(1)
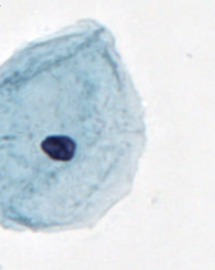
Gynecologic cytology (Pap test).
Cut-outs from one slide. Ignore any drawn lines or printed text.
{"finding": "superficial squamous cell(s)", "category": "normal cellular component"}
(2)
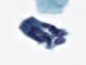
{"finding": "endocervical cell(s)", "category": "normal cellular component"}
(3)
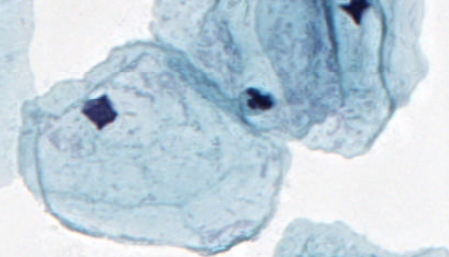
{"finding": "superficial squamous cell(s)", "category": "normal cellular component"}
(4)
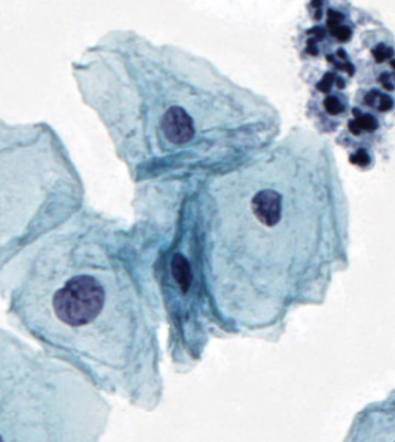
{"finding": "intermediate squamous cell(s)", "category": "normal cellular component"}
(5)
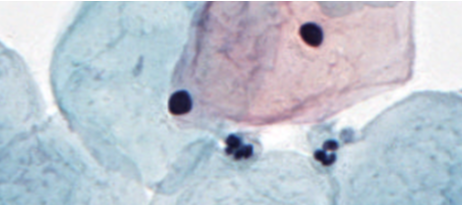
{"finding": "superficial squamous cell(s)", "category": "normal cellular component"}
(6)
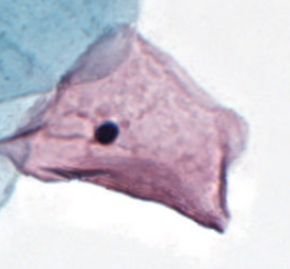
{"finding": "superficial squamous cell(s)", "category": "normal cellular component"}